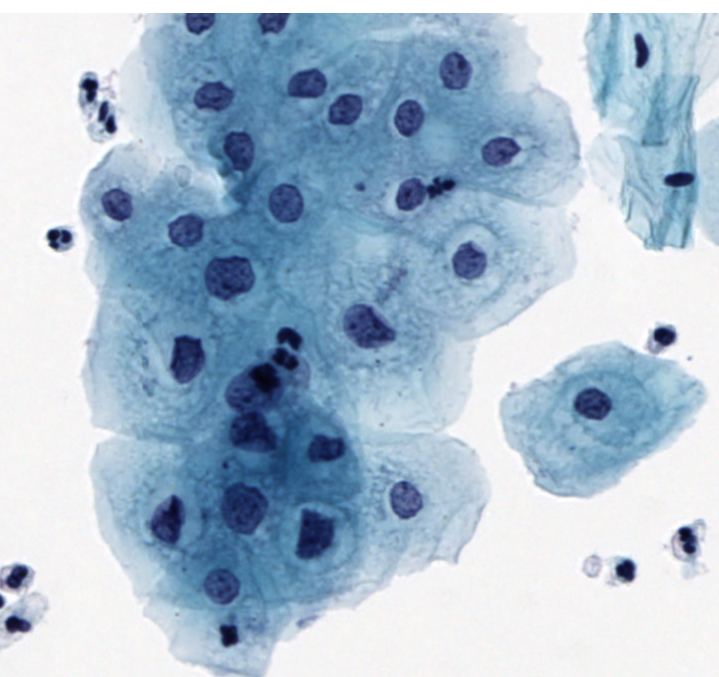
Papanicolaou-stained cervical cytology.
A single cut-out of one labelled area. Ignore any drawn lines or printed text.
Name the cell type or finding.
This shows intermediate squamous cell(s).